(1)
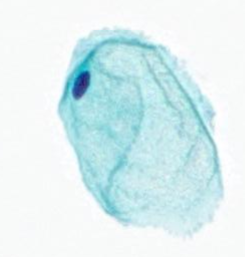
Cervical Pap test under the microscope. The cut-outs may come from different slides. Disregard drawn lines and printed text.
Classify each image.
Superficial squamous cell(s).
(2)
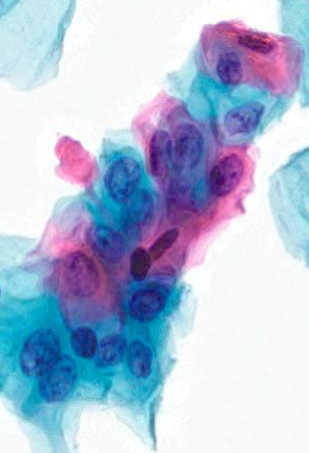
Seen here: low-grade squamous intraepithelial lesion (LSIL) (category: epithelial cell abnormality, squamous).
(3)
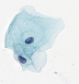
Read as intermediate squamous cell(s).
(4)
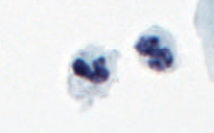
Polymorphonuclear neutrophil(s).
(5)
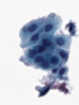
Interpretation: squamous metaplasia.
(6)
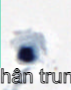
This shows lymphocyte(s).